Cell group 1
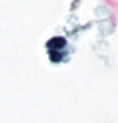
Gynecologic cytology (Pap test).
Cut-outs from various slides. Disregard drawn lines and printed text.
Finding: polymorphonuclear neutrophil(s)
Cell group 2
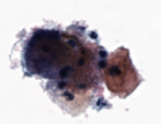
Finding: shift in flora suggestive of bacterial vaginosis
Category: organism
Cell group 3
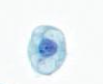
Finding: squamous metaplasia
Category: non-neoplastic finding
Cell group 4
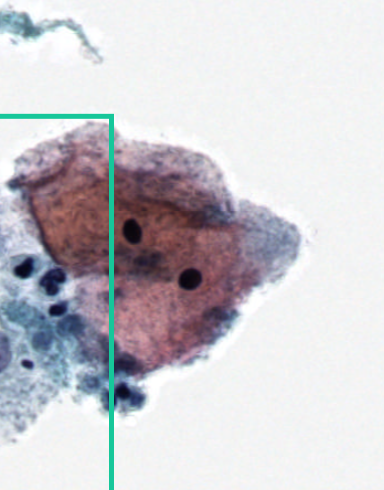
Finding: superficial squamous cell(s)
Category: normal cellular component
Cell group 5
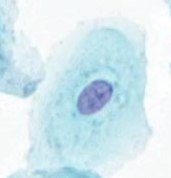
Finding: intermediate squamous cell(s)
Category: normal cellular component
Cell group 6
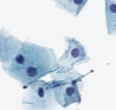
Finding: fungal organisms morphologically consistent with Candida spp.
Category: organism